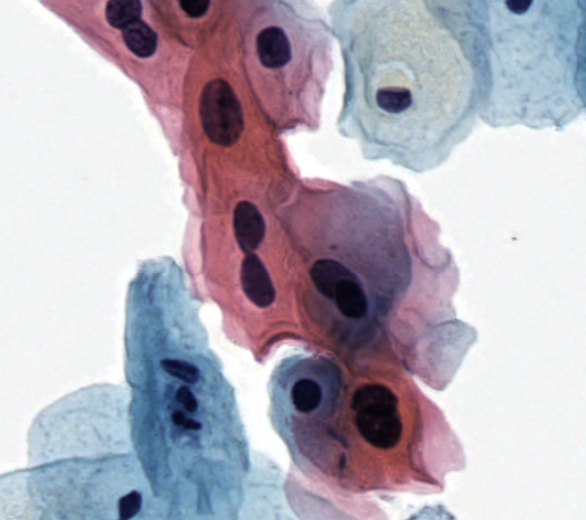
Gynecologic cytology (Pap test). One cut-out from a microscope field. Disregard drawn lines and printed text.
The finding here is LSIL.